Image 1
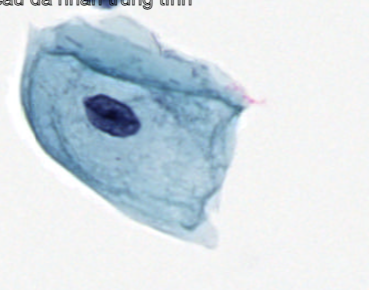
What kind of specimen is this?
Cervical Pap test under the microscope.
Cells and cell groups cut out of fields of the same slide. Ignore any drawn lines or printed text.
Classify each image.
Atypical squamous cells of undetermined significance (ASC-US). Category: epithelial cell abnormality, squamous.
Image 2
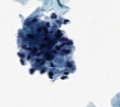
This shows polymorphonuclear neutrophil(s).
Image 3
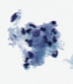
Polymorphonuclear neutrophil(s).
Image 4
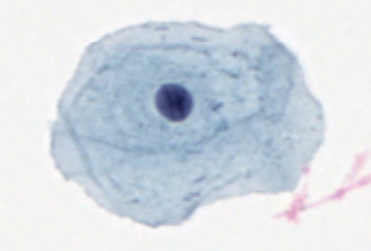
This shows intermediate squamous cell(s).